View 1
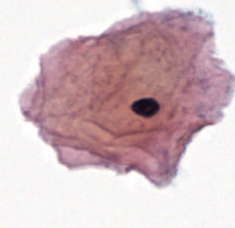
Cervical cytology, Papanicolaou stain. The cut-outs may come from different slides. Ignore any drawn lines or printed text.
Seen here: superficial squamous cell(s) (category: normal cellular component).
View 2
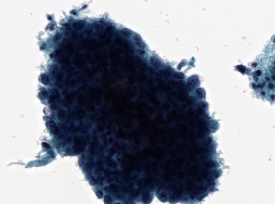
Read as high-grade squamous intraepithelial lesion (HSIL).
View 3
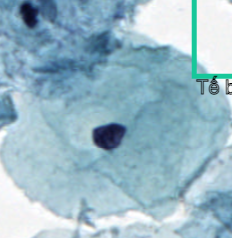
Intermediate squamous cell(s).
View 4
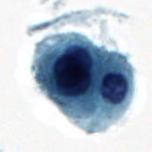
Interpretation: low-grade squamous intraepithelial lesion (LSIL).